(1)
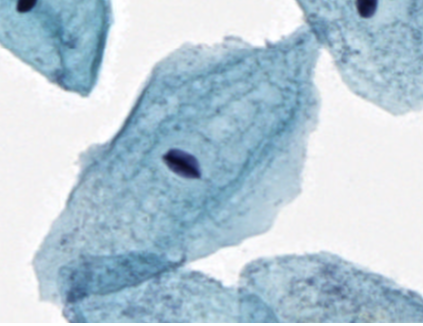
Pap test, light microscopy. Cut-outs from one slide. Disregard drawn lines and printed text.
Seen here: intermediate squamous cell(s) (category: normal cellular component).
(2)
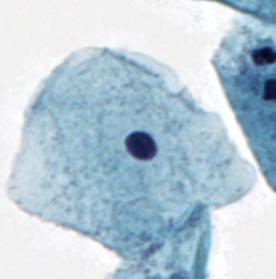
Intermediate squamous cell(s).
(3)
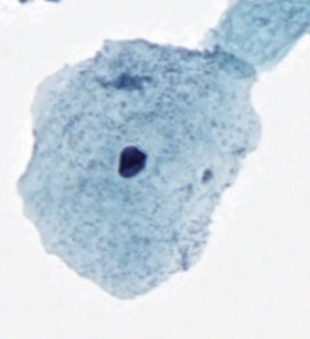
Intermediate squamous cell(s). Category: normal cellular component.
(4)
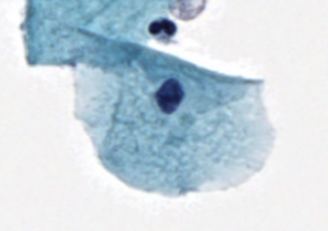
Interpretation: intermediate squamous cell(s).
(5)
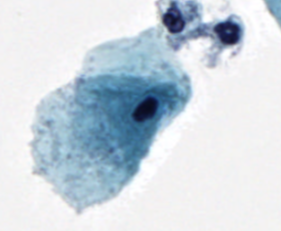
Intermediate squamous cell(s).
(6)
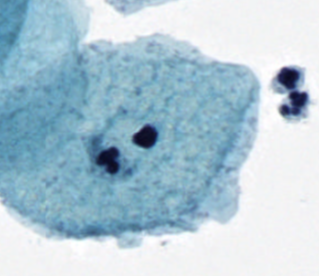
Superficial squamous cell(s). Category: normal cellular component.